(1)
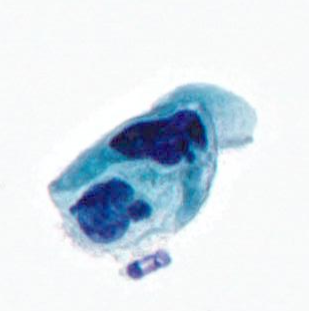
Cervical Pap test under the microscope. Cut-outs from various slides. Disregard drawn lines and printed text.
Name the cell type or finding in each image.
Interpretation: HSIL.
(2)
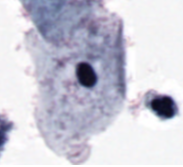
Superficial squamous cell(s). Category: normal cellular component.
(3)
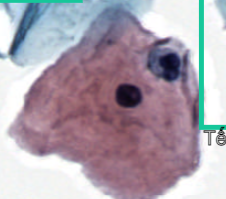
Superficial squamous cell(s). Category: normal cellular component.
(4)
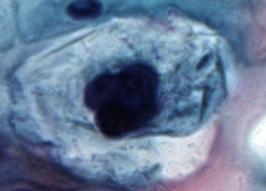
The finding here is LSIL.